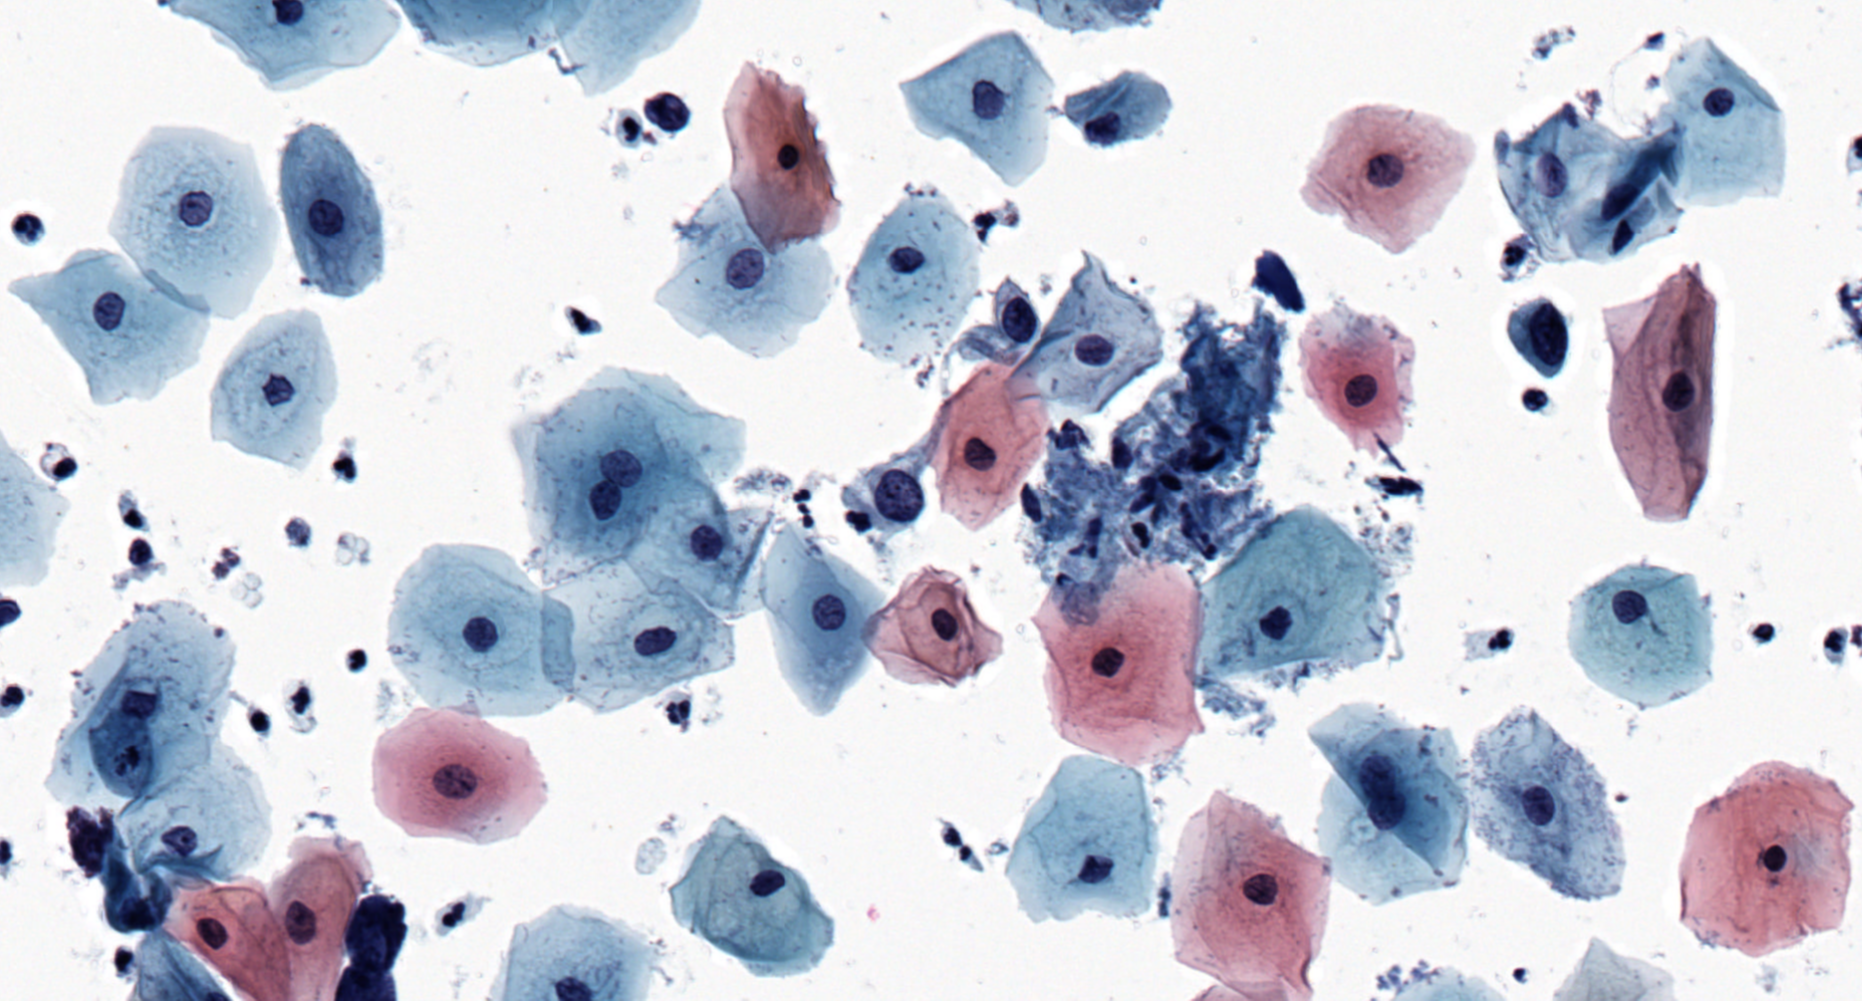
Pap test, light microscopy.
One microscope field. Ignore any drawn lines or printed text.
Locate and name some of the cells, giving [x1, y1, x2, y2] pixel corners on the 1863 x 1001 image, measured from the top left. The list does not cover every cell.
1. ASC-US: [651, 768, 872, 988]
2. Superficial squamous cell(s): [683, 38, 876, 257]
3. High-grade squamous intraepithelial lesion (HSIL): [831, 411, 976, 576]
4. Superficial squamous cell(s): [858, 556, 1028, 717]
5. ASC-US: [915, 339, 1076, 533]
6. High-grade squamous intraepithelial lesion (HSIL): [937, 252, 1077, 389]
7. High-grade squamous intraepithelial lesion (HSIL): [986, 256, 1073, 370]
8. Superficial squamous cell(s): [1022, 531, 1250, 781]
9. ASC-US: [1293, 259, 1464, 471]
10. High-grade squamous intraepithelial lesion (HSIL): [1486, 257, 1620, 411]
11. Superficial squamous cell(s): [1626, 19, 1847, 227]
12. Superficial squamous cell(s): [1651, 740, 1863, 991]